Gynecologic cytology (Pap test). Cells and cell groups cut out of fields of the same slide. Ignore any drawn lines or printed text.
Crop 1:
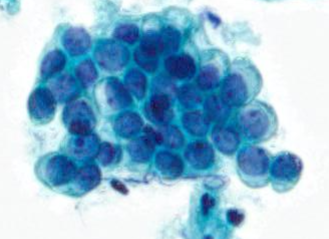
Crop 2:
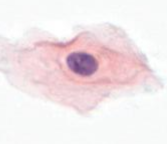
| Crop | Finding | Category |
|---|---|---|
| 1 | endocervical glandular cell(s) | normal cellular component |
| 2 | keratotic change | non-neoplastic finding |